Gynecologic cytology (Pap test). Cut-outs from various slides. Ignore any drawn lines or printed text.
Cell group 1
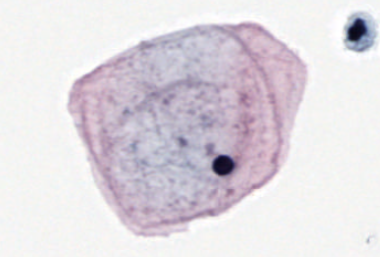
Finding: superficial squamous cell(s)
Category: normal cellular component
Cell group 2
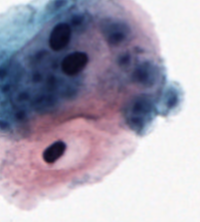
Finding: intermediate squamous cell(s)
Category: normal cellular component
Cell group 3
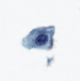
Finding: squamous metaplasia
Category: non-neoplastic finding
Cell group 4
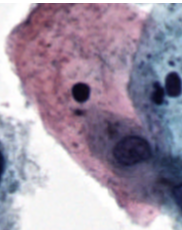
Finding: superficial squamous cell(s)
Category: normal cellular component
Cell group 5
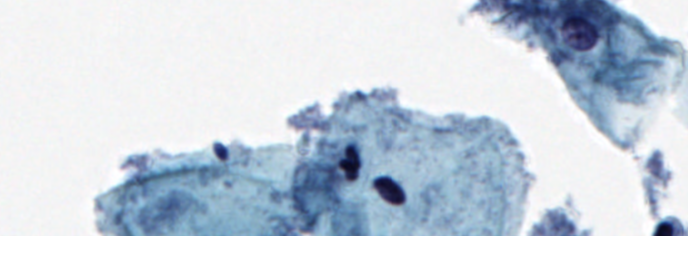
Finding: Gardnerella vaginalis
Category: organism
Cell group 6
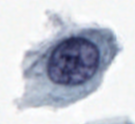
Finding: HSIL
Category: epithelial cell abnormality, squamous